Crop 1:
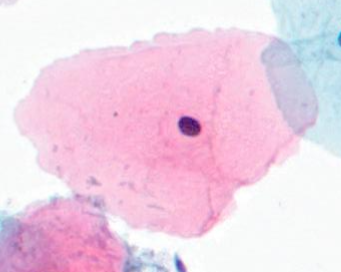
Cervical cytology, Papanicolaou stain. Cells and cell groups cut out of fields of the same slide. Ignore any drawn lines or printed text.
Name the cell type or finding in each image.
This shows superficial squamous cell(s).
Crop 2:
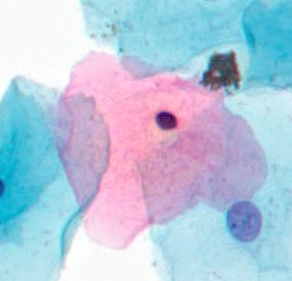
The finding here is superficial squamous cell(s).
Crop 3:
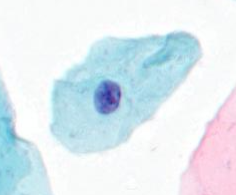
Read as intermediate squamous cell(s).
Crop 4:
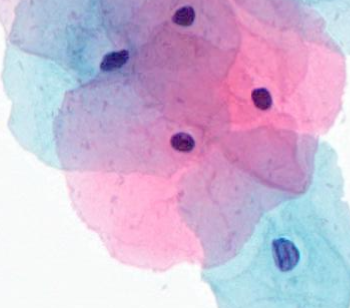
Superficial squamous cell(s).
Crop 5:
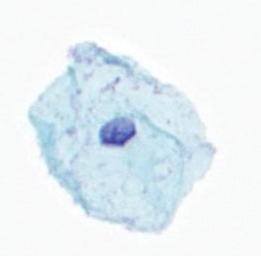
Intermediate squamous cell(s). Category: normal cellular component.
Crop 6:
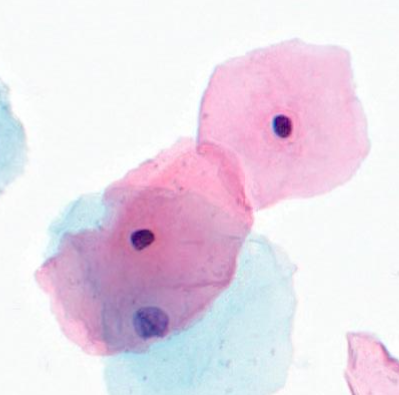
Interpretation: superficial squamous cell(s).